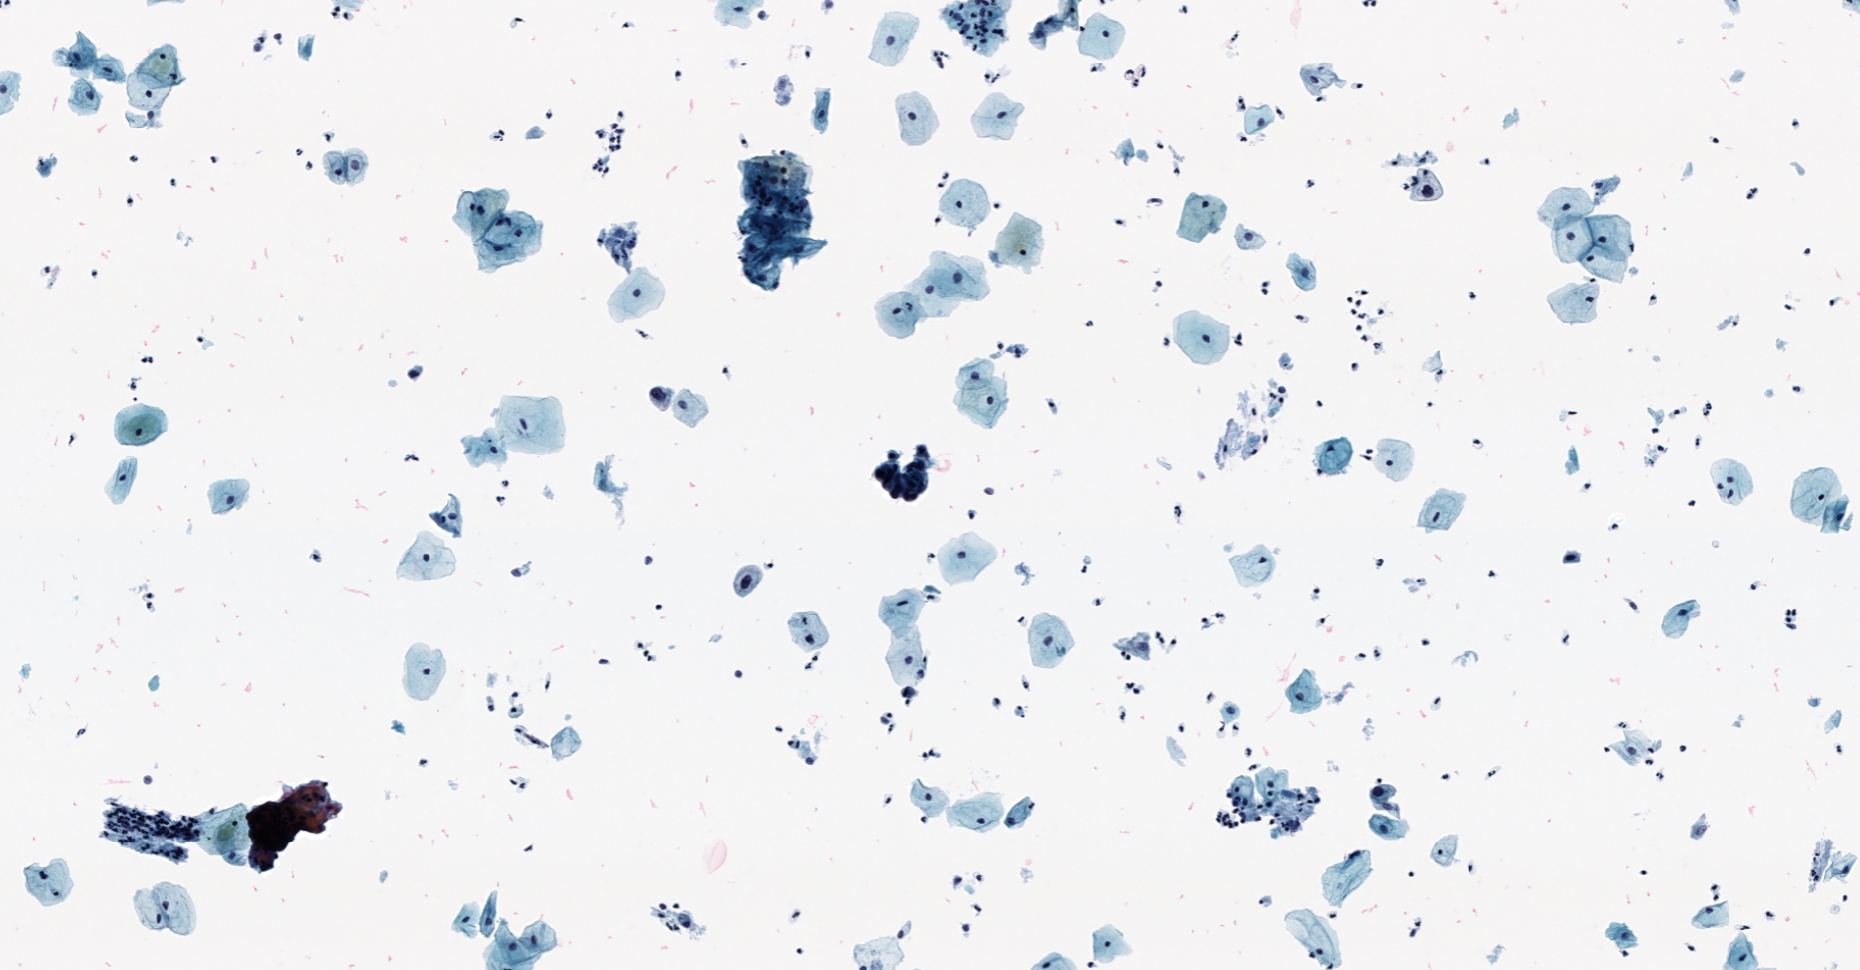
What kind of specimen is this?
Gynecologic cytology (Pap test).
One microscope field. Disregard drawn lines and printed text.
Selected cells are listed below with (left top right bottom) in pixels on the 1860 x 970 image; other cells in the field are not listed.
1. Atypical squamous cells, cannot exclude HSIL (ASC-H): (635 374 695 419)
2. HSIL: (822 407 1007 528)